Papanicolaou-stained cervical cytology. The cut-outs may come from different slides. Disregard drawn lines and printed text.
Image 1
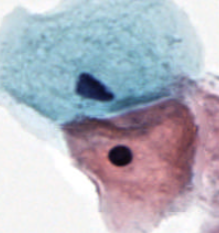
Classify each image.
Read as superficial squamous cell(s).
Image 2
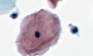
Superficial squamous cell(s).